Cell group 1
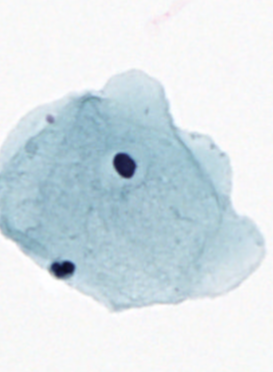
Papanicolaou-stained cervical cytology.
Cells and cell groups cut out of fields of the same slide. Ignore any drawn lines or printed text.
Finding: superficial squamous cell(s)
Category: normal cellular component
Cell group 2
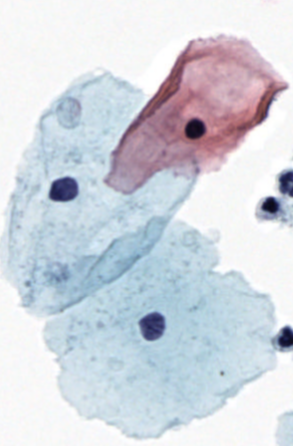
Finding: superficial squamous cell(s)
Category: normal cellular component
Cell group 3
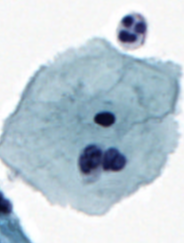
Finding: superficial squamous cell(s)
Category: normal cellular component
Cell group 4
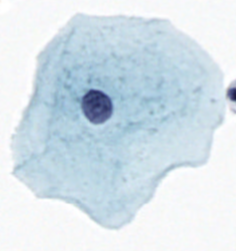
Finding: intermediate squamous cell(s)
Category: normal cellular component
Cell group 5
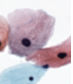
Finding: atypical squamous cells of undetermined significance (ASC-US)
Category: epithelial cell abnormality, squamous
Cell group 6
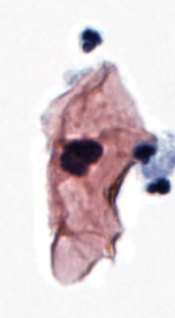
Finding: atypical squamous cells of undetermined significance (ASC-US)
Category: epithelial cell abnormality, squamous